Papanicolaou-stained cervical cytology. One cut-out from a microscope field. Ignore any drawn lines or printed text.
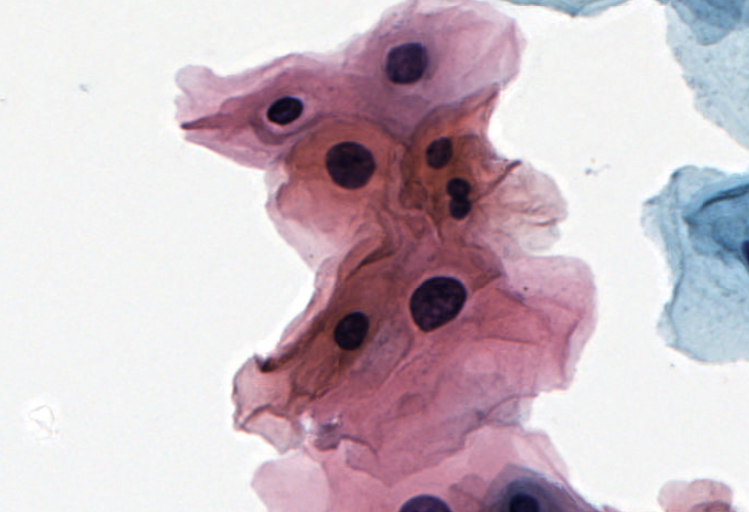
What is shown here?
The finding here is ASC-US.